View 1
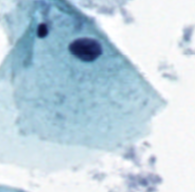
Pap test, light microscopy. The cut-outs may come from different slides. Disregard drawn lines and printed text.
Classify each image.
Superficial squamous cell(s).
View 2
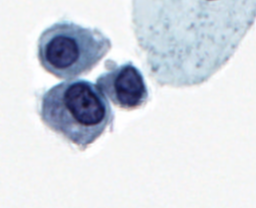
Read as LSIL.
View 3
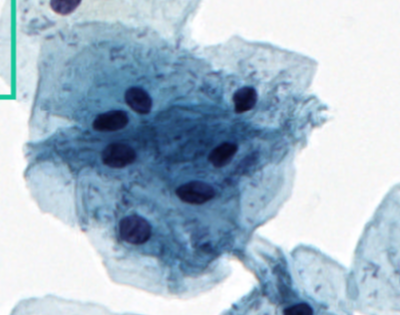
Interpretation: intermediate squamous cell(s).
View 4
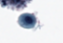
Read as basal cell(s).
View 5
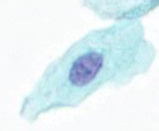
Read as intermediate squamous cell(s).